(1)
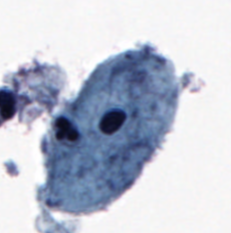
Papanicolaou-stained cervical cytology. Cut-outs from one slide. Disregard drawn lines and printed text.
Finding: superficial squamous cell(s)
Category: normal cellular component
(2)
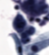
Finding: HSV-infected cell(s)
Category: organism